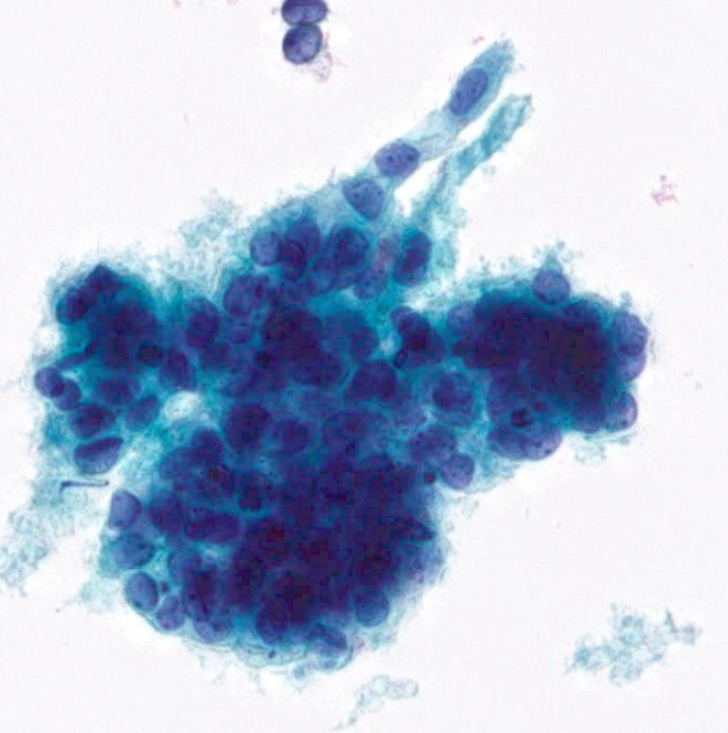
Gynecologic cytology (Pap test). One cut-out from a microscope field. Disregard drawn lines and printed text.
Interpretation: endocervical cell(s).